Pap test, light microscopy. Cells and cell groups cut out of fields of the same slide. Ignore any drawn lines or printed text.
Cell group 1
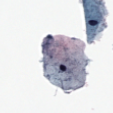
Finding: superficial squamous cell(s)
Category: normal cellular component
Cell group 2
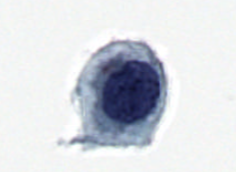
Finding: HSIL
Category: epithelial cell abnormality, squamous